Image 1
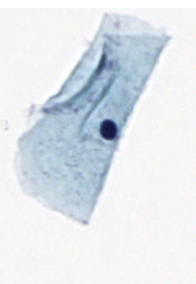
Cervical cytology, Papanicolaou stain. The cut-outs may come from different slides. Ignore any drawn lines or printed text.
Finding: superficial squamous cell(s)
Category: normal cellular component
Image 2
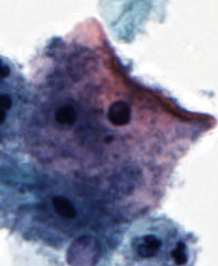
Finding: Gardnerella vaginalis
Category: organism
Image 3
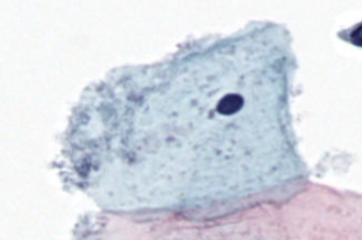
Finding: intermediate squamous cell(s)
Category: normal cellular component
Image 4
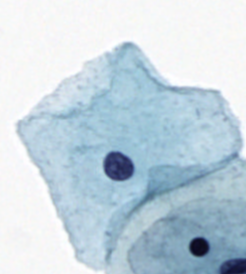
Finding: intermediate squamous cell(s)
Category: normal cellular component
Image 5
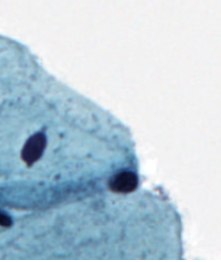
Finding: superficial squamous cell(s)
Category: normal cellular component
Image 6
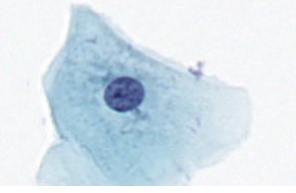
Finding: intermediate squamous cell(s)
Category: normal cellular component